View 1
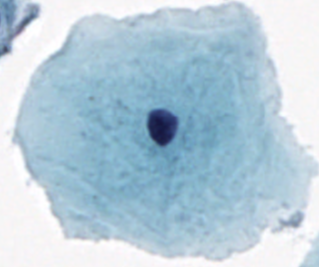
Cervical cytology, Papanicolaou stain.
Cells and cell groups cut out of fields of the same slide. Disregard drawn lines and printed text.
{"finding": "superficial squamous cell(s)", "category": "normal cellular component"}
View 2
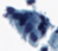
{"finding": "endocervical cell(s)", "category": "normal cellular component"}
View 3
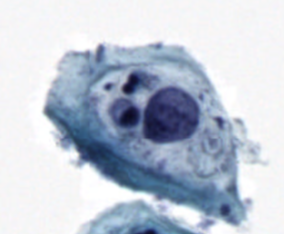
{"finding": "LSIL", "category": "epithelial cell abnormality, squamous"}